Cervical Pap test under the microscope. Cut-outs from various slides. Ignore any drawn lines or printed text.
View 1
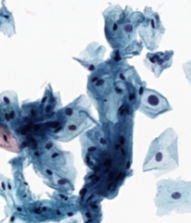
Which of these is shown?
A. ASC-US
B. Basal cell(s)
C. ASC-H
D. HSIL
A. ASC-US
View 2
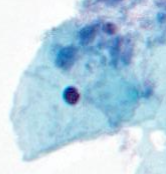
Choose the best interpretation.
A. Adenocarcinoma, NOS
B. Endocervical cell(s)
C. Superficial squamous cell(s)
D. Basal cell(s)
C. Superficial squamous cell(s)